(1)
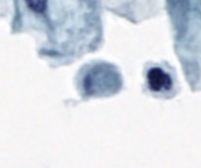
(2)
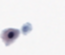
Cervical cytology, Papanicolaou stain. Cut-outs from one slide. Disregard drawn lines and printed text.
Image 1: Trichomonas vaginalis
Image 2: Trichomonas vaginalis